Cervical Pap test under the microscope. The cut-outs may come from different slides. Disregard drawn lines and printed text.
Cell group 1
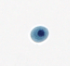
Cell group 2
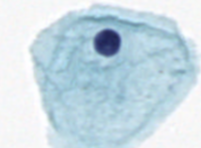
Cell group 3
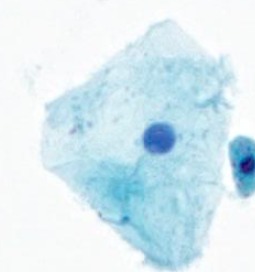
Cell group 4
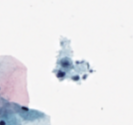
Cell group 1: basal cell(s)
Cell group 2: superficial squamous cell(s)
Cell group 3: intermediate squamous cell(s)
Cell group 4: Trichomonas vaginalis